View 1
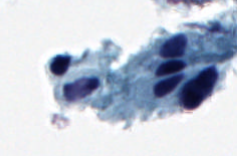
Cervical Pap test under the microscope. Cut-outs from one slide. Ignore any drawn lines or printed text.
Interpretation: endocervical glandular cell(s).
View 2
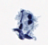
The finding here is endocervical glandular cell(s).
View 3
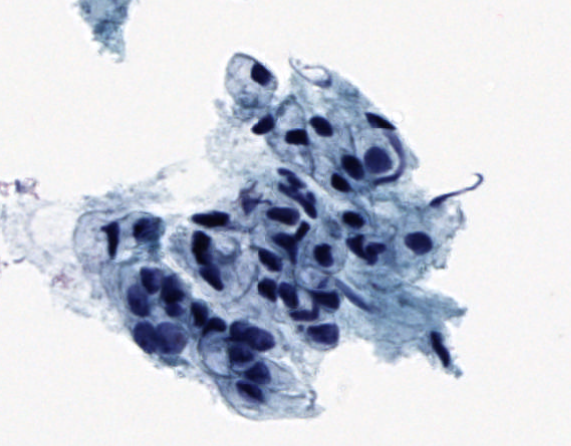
This shows endocervical glandular cell(s).
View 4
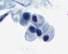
Endocervical glandular cell(s). Category: normal cellular component.
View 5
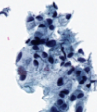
The finding here is endocervical glandular cell(s).
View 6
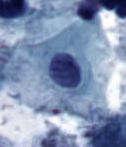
Read as intermediate squamous cell(s).